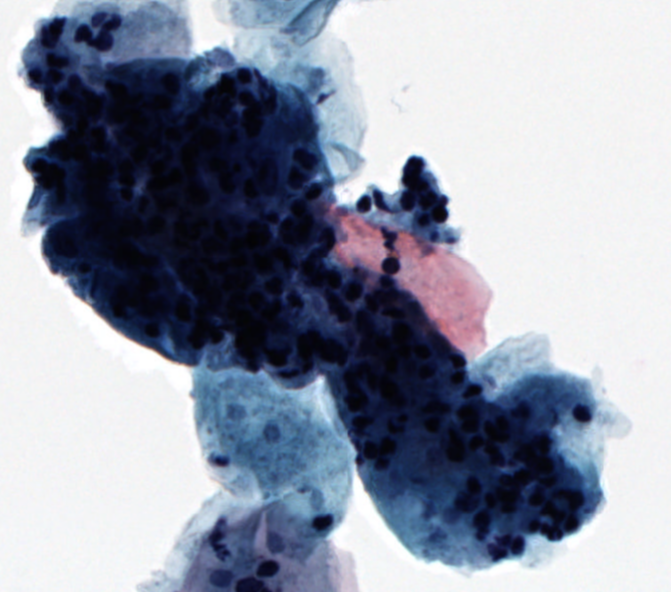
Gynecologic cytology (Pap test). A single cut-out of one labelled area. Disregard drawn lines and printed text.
This shows Gardnerella vaginalis.